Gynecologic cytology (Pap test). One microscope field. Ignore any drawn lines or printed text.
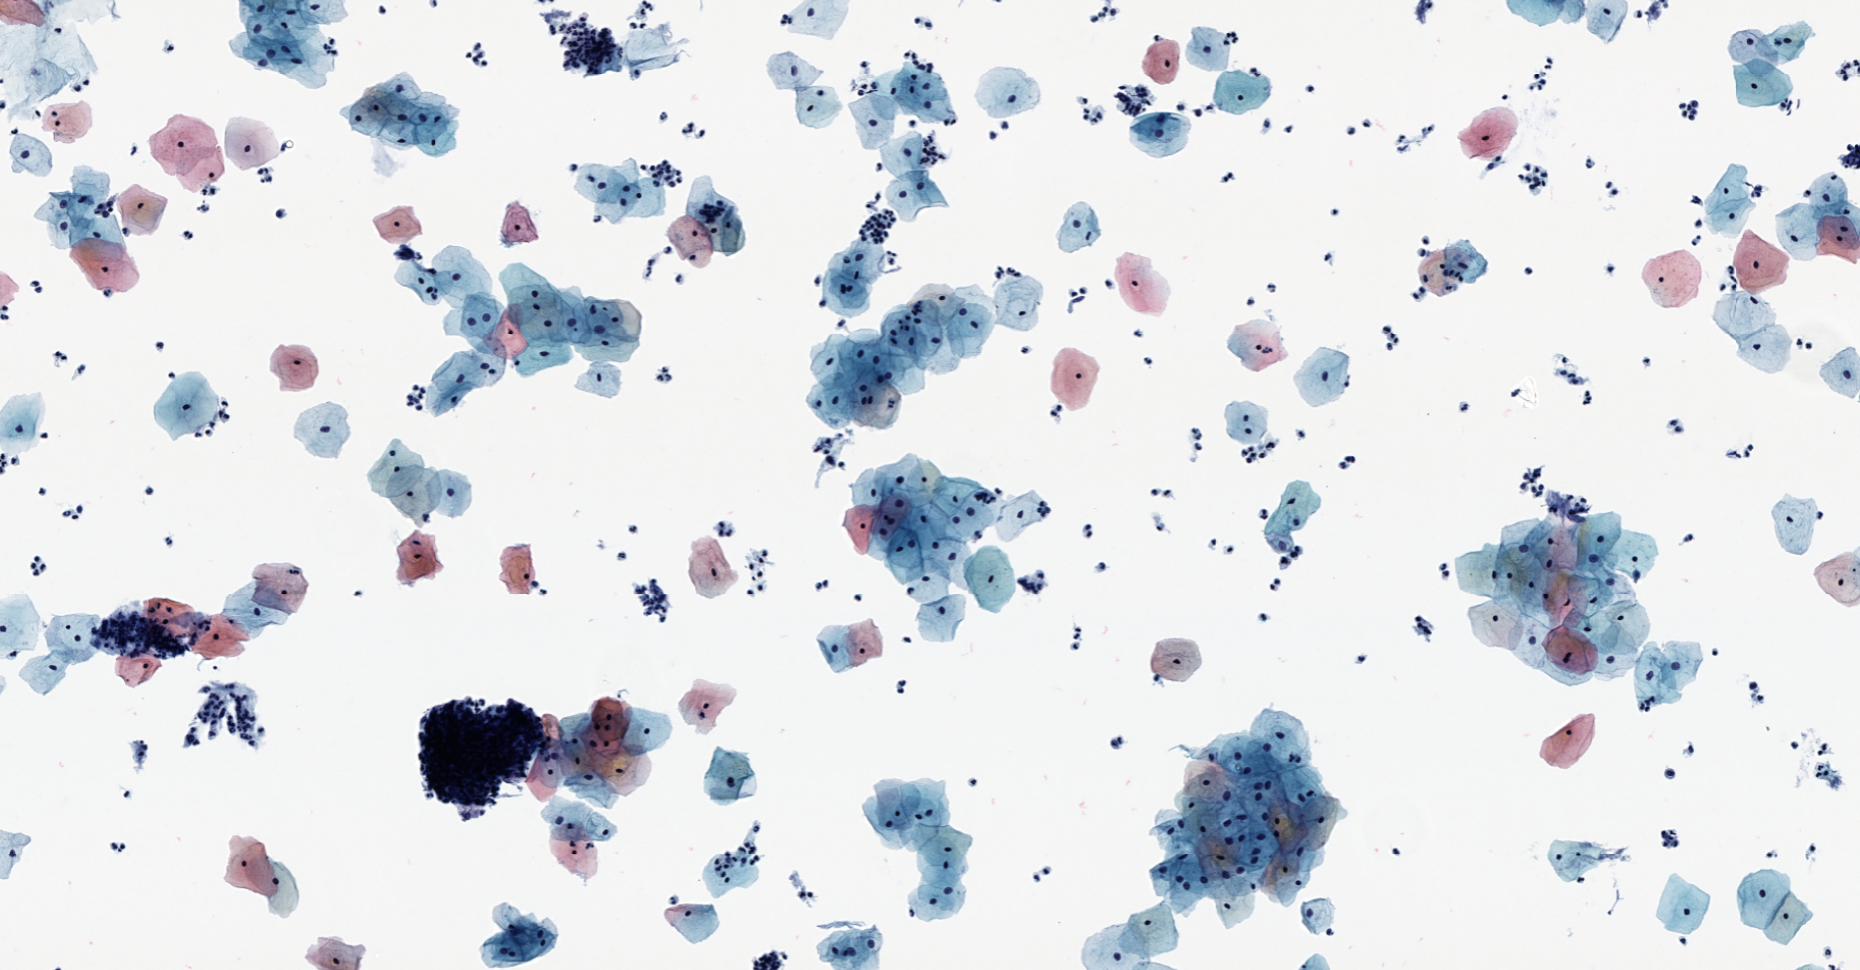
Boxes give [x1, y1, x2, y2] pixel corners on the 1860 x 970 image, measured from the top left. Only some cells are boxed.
Intermediate squamous cell(s) at [784, 423, 1075, 654]